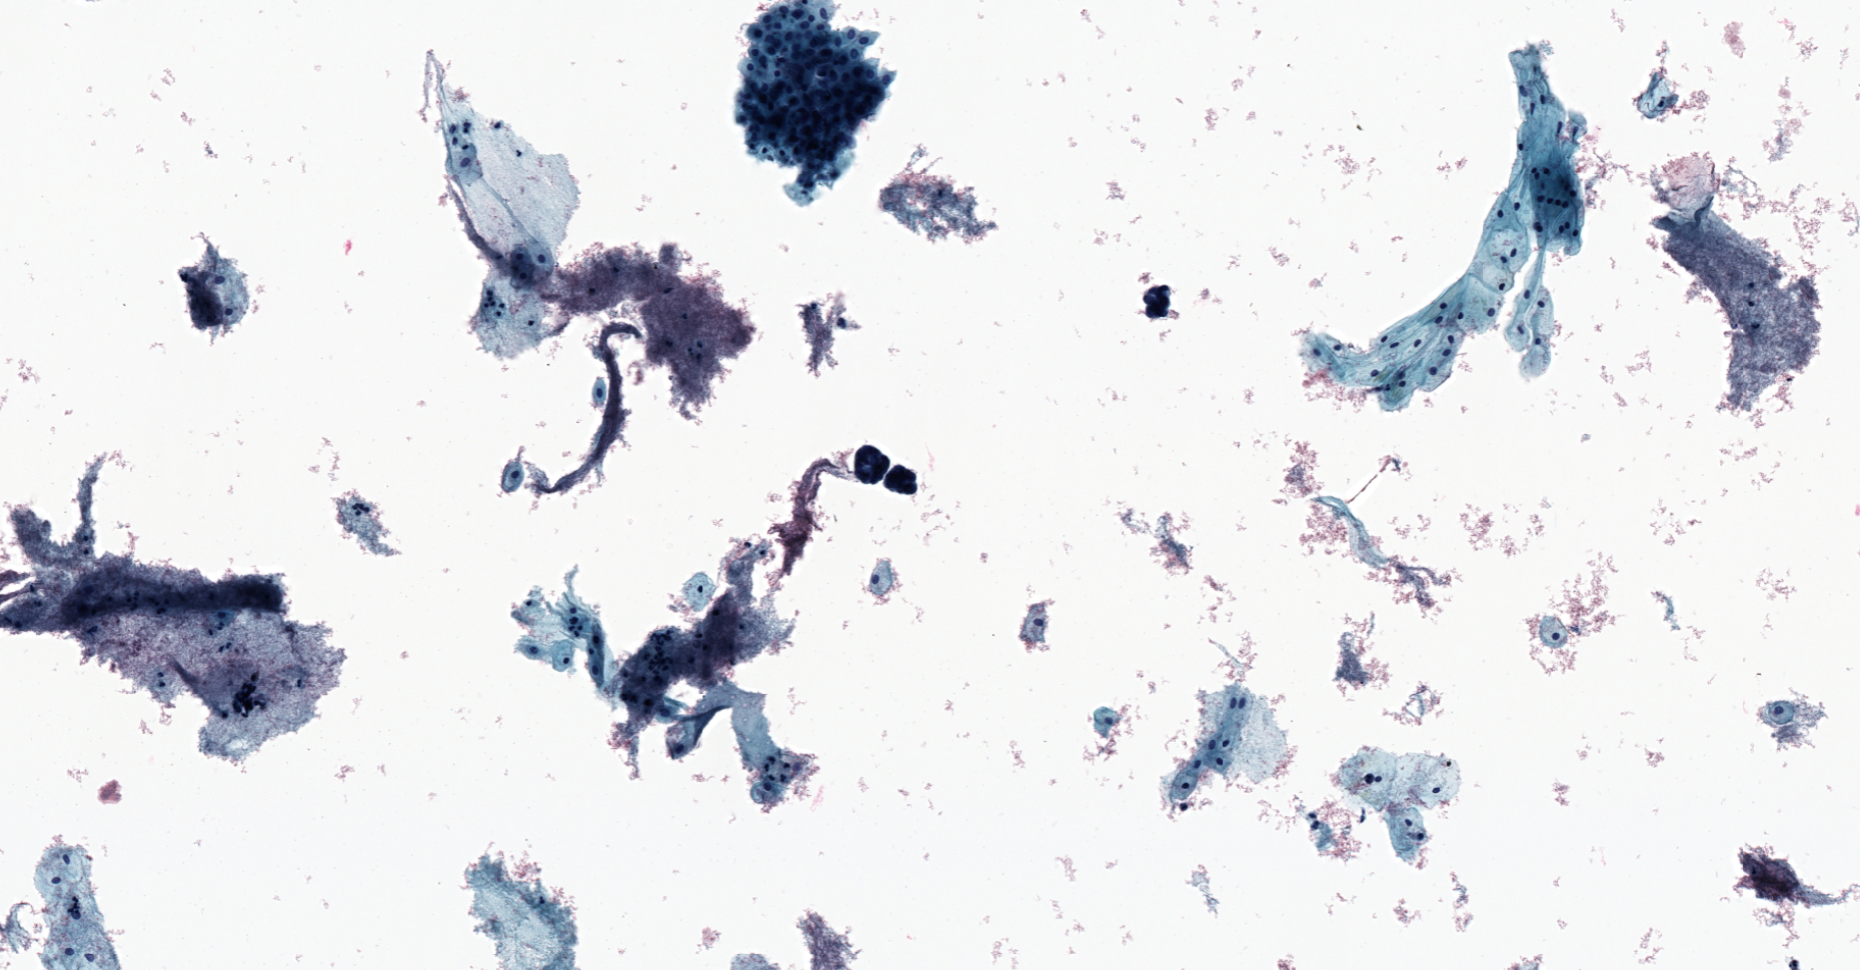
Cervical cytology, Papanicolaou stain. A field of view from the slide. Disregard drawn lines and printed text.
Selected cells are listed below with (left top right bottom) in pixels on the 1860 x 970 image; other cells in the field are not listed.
Parabasal cell(s) at (496 446 551 503)
Squamous metaplasia at (583 362 643 414)
Endocervical adenocarcinoma at (843 412 962 519)
Endocervical adenocarcinoma at (1128 270 1226 348)
Squamous metaplasia at (1166 668 1285 815)
Squamous metaplasia at (1757 683 1808 751)